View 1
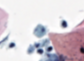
Pap test, light microscopy.
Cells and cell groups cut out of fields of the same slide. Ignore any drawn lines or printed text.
This shows Trichomonas vaginalis.
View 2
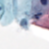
The finding here is Trichomonas vaginalis.
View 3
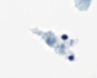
Seen here: Trichomonas vaginalis (category: organism).
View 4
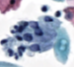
This shows endocervical cell(s).